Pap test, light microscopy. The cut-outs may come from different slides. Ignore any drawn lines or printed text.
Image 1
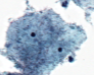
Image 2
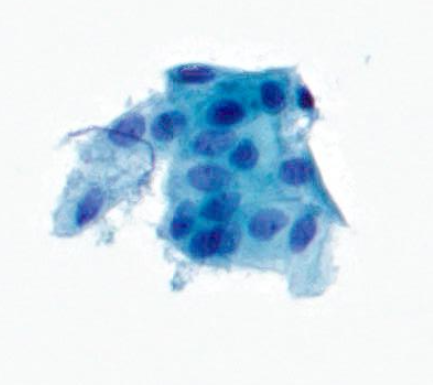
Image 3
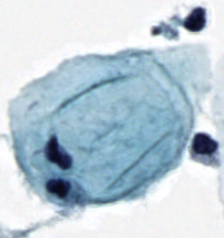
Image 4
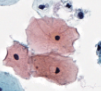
Image 1: Gardnerella vaginalis
Image 2: parabasal cell(s)
Image 3: intermediate squamous cell(s)
Image 4: superficial squamous cell(s)